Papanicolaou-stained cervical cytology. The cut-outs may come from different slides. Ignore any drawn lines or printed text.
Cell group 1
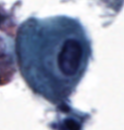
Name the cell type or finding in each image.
Squamous metaplasia.
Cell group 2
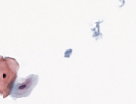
Seen here: Trichomonas vaginalis (category: organism).
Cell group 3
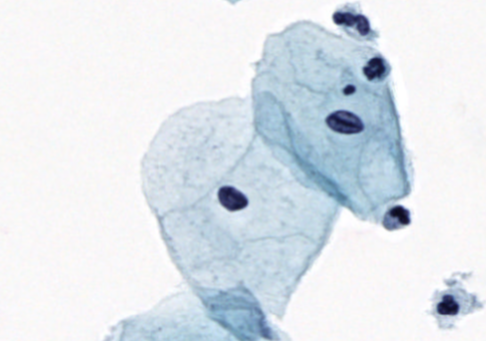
The finding here is intermediate squamous cell(s).
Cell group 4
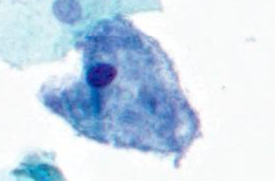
Seen here: Gardnerella vaginalis (category: organism).
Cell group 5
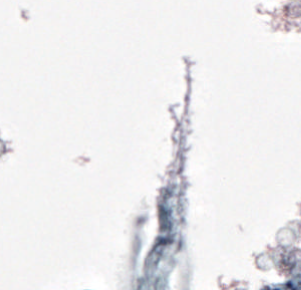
Seen here: fungal organisms morphologically consistent with Candida spp. (category: organism).